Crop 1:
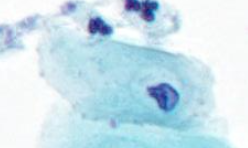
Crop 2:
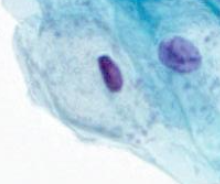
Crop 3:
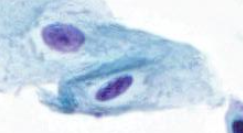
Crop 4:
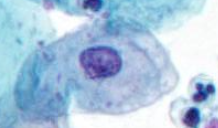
Gynecologic cytology (Pap test).
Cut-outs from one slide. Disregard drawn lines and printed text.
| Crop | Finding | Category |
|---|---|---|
| 1 | superficial squamous cell(s) | normal cellular component |
| 2 | superficial squamous cell(s) | normal cellular component |
| 3 | superficial squamous cell(s) | normal cellular component |
| 4 | squamous metaplasia | non-neoplastic finding |